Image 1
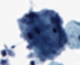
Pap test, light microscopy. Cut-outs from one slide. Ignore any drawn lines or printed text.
{"finding": "Gardnerella vaginalis", "category": "organism"}
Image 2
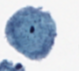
{"finding": "Gardnerella vaginalis", "category": "organism"}
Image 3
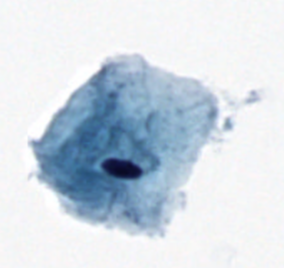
{"finding": "intermediate squamous cell(s)", "category": "normal cellular component"}
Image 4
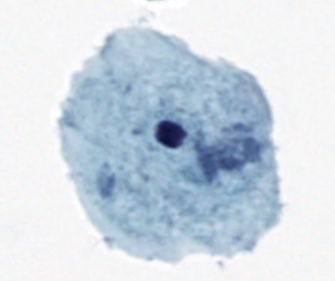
{"finding": "superficial squamous cell(s)", "category": "normal cellular component"}
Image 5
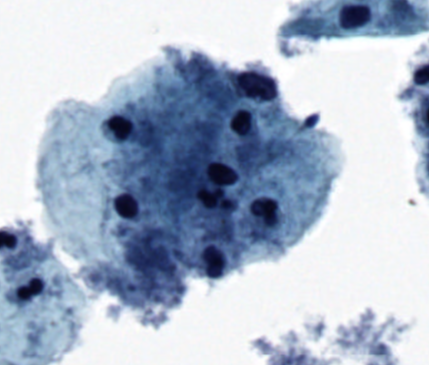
{"finding": "Gardnerella vaginalis", "category": "organism"}
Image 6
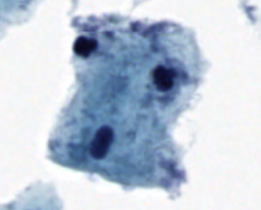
{"finding": "superficial squamous cell(s)", "category": "normal cellular component"}